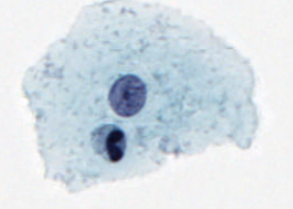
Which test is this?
Pap test, light microscopy.
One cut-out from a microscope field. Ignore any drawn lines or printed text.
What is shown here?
Seen here: intermediate squamous cell(s) (category: normal cellular component).